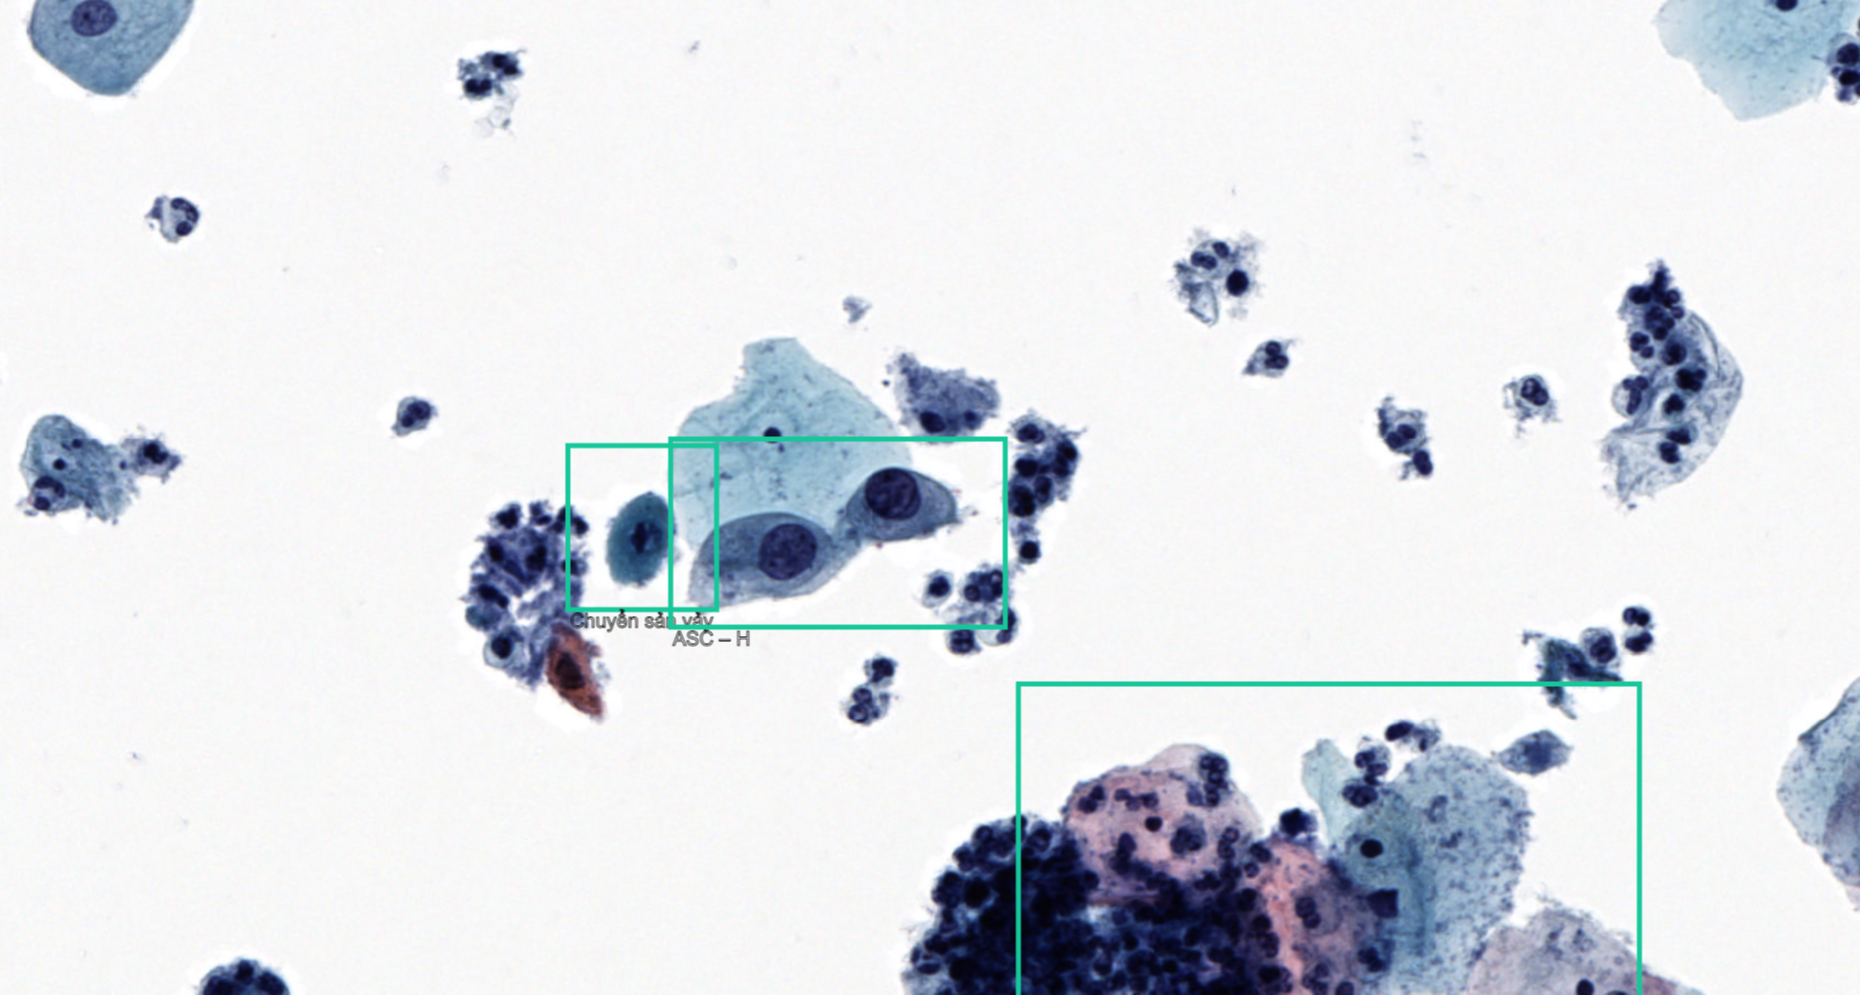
Gynecologic cytology (Pap test).
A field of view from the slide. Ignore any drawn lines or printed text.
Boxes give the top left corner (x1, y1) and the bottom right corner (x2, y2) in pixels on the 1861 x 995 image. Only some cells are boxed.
- x1=671, y1=440, x2=1006, y2=628: atypical squamous cells, cannot exclude HSIL (ASC-H)
- x1=1019, y1=684, x2=1640, y2=995: Gardnerella vaginalis (shift in flora suggestive of bacterial vaginosis)